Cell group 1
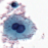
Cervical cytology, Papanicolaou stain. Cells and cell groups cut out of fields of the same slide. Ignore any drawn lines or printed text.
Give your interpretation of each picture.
This shows squamous metaplasia.
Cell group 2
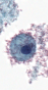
Read as squamous metaplasia.